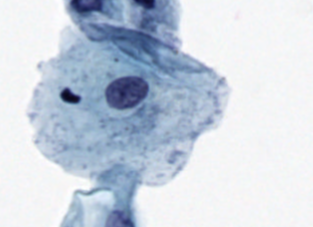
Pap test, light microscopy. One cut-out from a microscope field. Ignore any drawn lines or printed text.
Seen here: intermediate squamous cell(s) (category: normal cellular component).